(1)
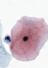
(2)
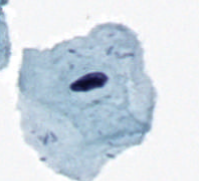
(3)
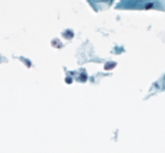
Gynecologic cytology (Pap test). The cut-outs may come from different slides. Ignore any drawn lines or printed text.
Image 1: superficial squamous cell(s)
Image 2: superficial squamous cell(s)
Image 3: Trichomonas vaginalis